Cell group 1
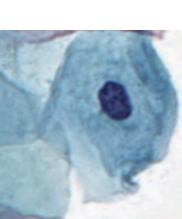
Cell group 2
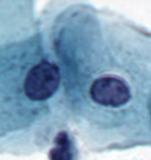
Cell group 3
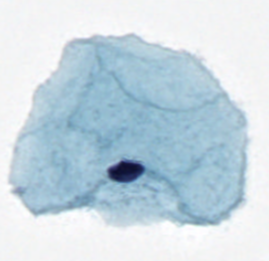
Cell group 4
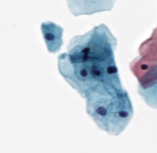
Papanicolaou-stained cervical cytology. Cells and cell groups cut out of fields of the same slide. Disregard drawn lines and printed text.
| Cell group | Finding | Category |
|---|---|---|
| 1 | intermediate squamous cell(s) | normal cellular component |
| 2 | intermediate squamous cell(s) | normal cellular component |
| 3 | intermediate squamous cell(s) | normal cellular component |
| 4 | intermediate squamous cell(s) | normal cellular component |